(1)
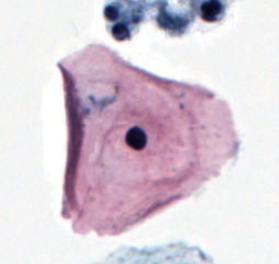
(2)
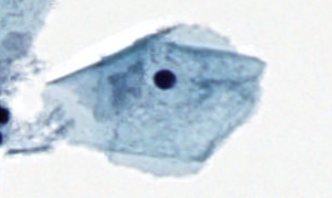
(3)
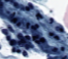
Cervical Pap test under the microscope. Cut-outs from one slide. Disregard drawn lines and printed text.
Image 1: superficial squamous cell(s)
Image 2: superficial squamous cell(s)
Image 3: neutrophil(s)